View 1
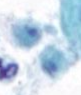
Cervical cytology, Papanicolaou stain.
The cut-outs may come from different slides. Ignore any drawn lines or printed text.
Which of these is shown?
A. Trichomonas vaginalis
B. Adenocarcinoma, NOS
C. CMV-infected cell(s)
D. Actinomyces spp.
A. Trichomonas vaginalis
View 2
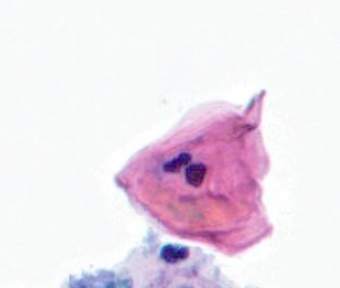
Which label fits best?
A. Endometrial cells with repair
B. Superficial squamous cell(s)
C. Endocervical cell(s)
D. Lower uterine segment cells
B. Superficial squamous cell(s)
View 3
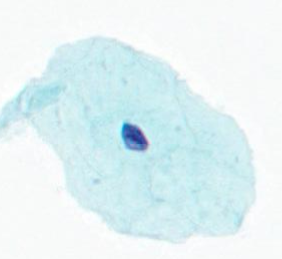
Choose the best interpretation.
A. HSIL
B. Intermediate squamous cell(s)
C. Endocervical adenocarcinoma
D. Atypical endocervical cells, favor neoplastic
B. Intermediate squamous cell(s)